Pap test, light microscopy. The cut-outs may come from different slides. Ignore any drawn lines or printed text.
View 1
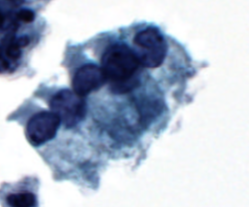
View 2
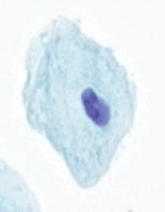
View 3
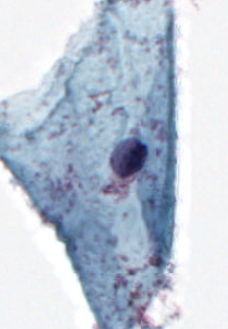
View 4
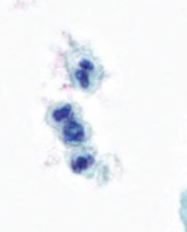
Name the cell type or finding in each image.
View 1: endocervical cell(s)
View 2: intermediate squamous cell(s)
View 3: intermediate squamous cell(s)
View 4: polymorphonuclear neutrophil(s)